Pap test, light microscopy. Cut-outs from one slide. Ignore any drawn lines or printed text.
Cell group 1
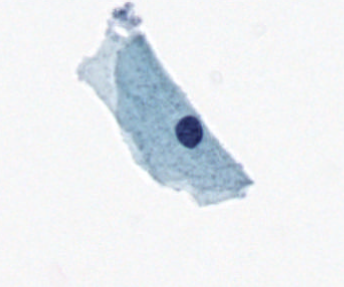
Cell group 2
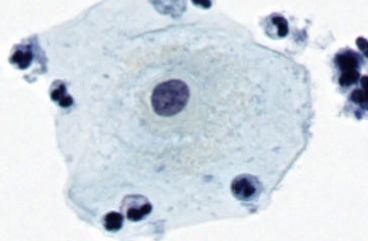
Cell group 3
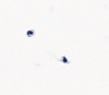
Cell group 1: intermediate squamous cell(s)
Cell group 2: intermediate squamous cell(s)
Cell group 3: neutrophil(s)